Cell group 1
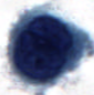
Papanicolaou-stained cervical cytology.
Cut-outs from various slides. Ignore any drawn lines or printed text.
Interpretation: ASC-H.
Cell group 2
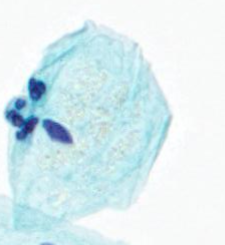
Intermediate squamous cell(s).
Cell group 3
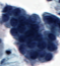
Read as endocervical glandular cell(s).
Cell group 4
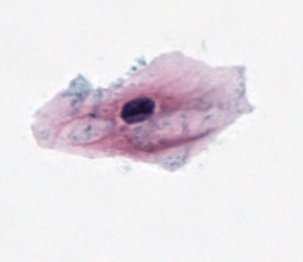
Superficial squamous cell(s).